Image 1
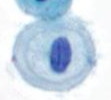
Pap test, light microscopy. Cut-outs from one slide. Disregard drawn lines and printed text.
{"finding": "parabasal cell(s)", "category": "normal cellular component"}
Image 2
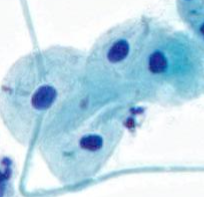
{"finding": "squamous metaplasia", "category": "non-neoplastic finding"}
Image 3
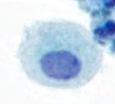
{"finding": "parabasal cell(s)", "category": "normal cellular component"}
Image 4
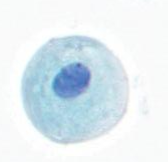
{"finding": "parabasal cell(s)", "category": "normal cellular component"}
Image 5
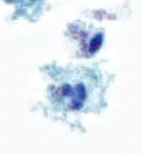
{"finding": "neutrophil(s)"}